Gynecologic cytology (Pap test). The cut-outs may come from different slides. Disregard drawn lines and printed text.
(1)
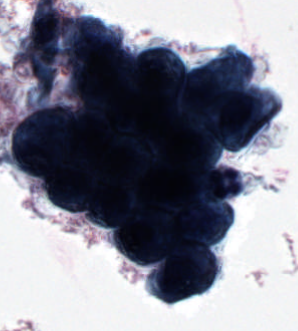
{"finding": "endocervical cell(s)", "category": "normal cellular component"}
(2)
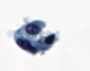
{"finding": "endocervical cell(s)", "category": "normal cellular component"}
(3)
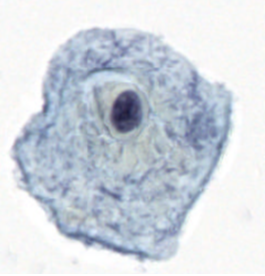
{"finding": "intermediate squamous cell(s)", "category": "normal cellular component"}
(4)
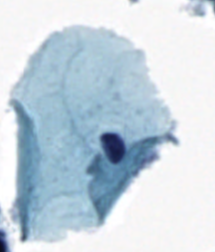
{"finding": "intermediate squamous cell(s)", "category": "normal cellular component"}
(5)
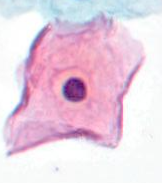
{"finding": "superficial squamous cell(s)", "category": "normal cellular component"}
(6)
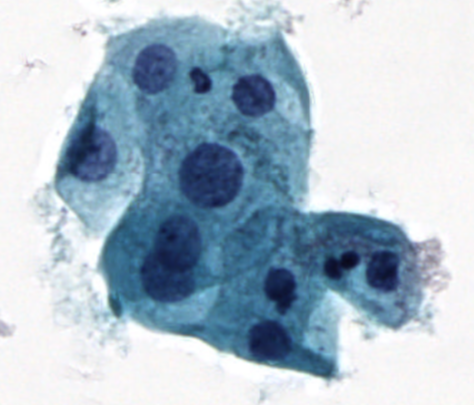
{"finding": "ASC-US", "category": "epithelial cell abnormality, squamous"}
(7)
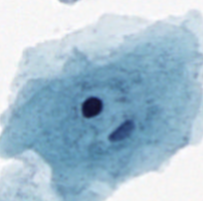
{"finding": "superficial squamous cell(s)", "category": "normal cellular component"}
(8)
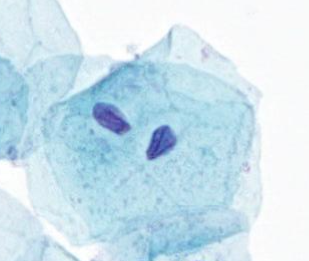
{"finding": "intermediate squamous cell(s)", "category": "normal cellular component"}